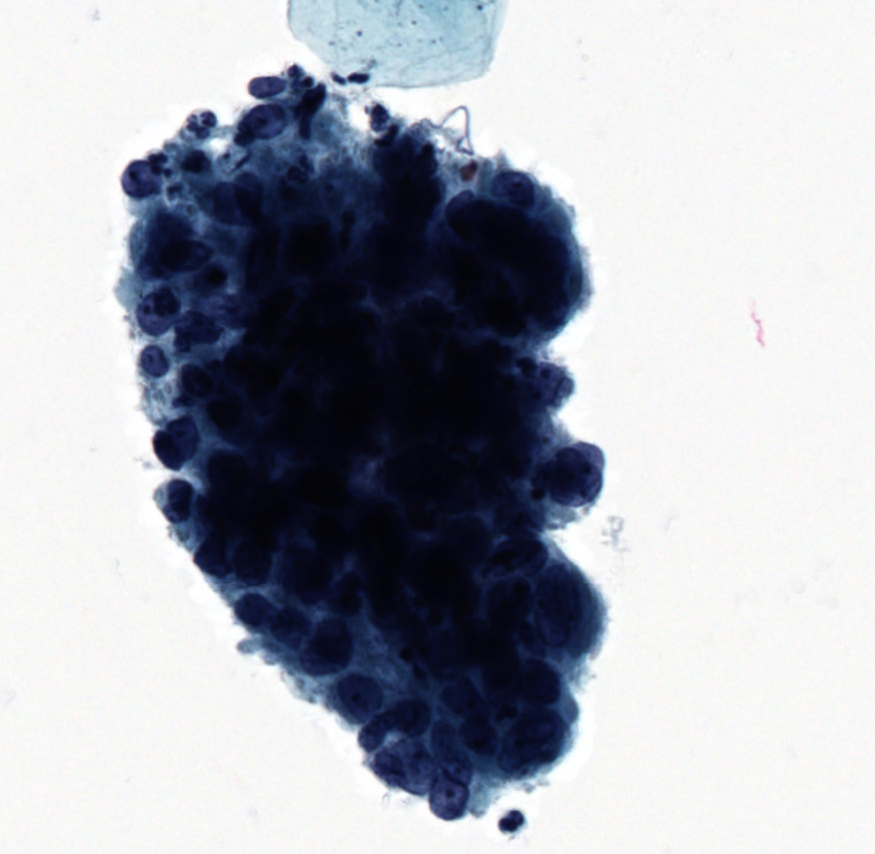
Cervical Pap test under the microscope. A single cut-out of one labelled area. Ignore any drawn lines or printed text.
{"finding": "atypical glandular cells, favor neoplastic", "category": "epithelial cell abnormality, glandular"}